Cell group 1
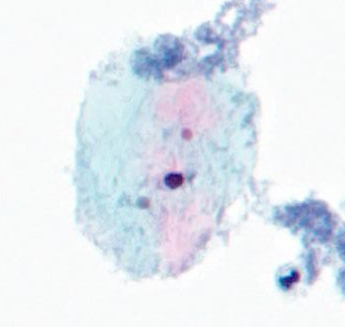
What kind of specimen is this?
Cervical cytology, Papanicolaou stain.
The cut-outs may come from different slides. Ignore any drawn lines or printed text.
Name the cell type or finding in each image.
The finding here is superficial squamous cell(s).
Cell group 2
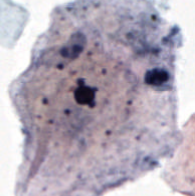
The finding here is superficial squamous cell(s).
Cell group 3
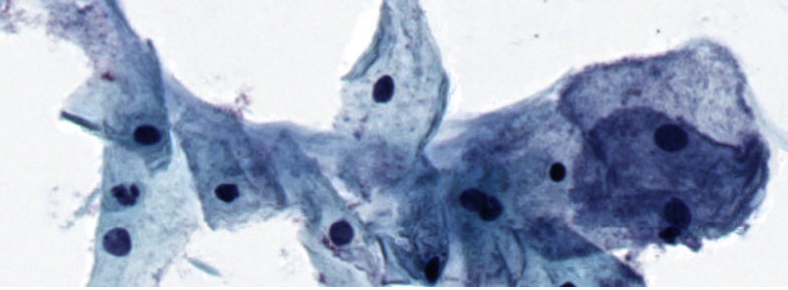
Read as intermediate squamous cell(s).
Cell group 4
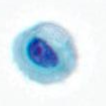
Interpretation: squamous metaplasia.
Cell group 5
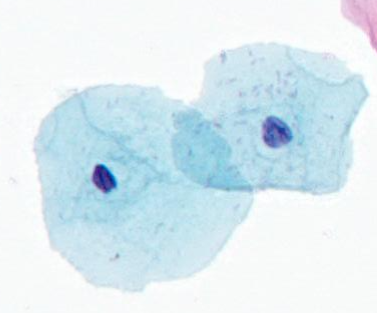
Seen here: intermediate squamous cell(s) (category: normal cellular component).